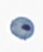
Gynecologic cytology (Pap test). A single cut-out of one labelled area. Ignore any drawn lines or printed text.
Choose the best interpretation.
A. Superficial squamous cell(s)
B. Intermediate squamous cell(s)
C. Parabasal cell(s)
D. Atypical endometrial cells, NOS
C. Parabasal cell(s)